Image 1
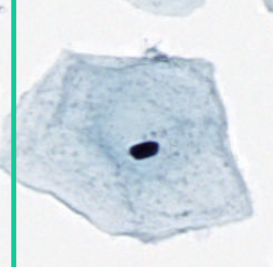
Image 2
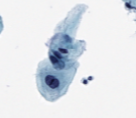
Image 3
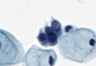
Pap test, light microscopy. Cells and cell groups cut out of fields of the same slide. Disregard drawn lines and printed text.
Image 1: superficial squamous cell(s)
Image 2: atypical squamous cells of undetermined significance (ASC-US)
Image 3: endocervical glandular cell(s)